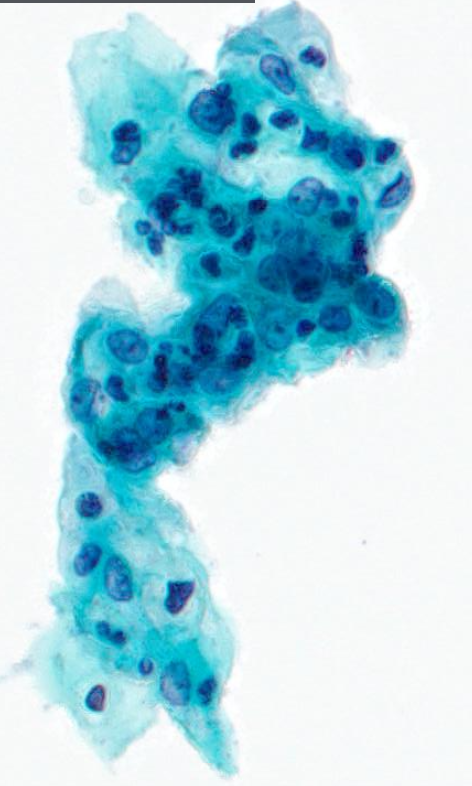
Pap test, light microscopy.
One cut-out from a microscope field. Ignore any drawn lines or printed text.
LSIL.